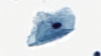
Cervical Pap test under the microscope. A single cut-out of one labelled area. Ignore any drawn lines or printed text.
Read as intermediate squamous cell(s).